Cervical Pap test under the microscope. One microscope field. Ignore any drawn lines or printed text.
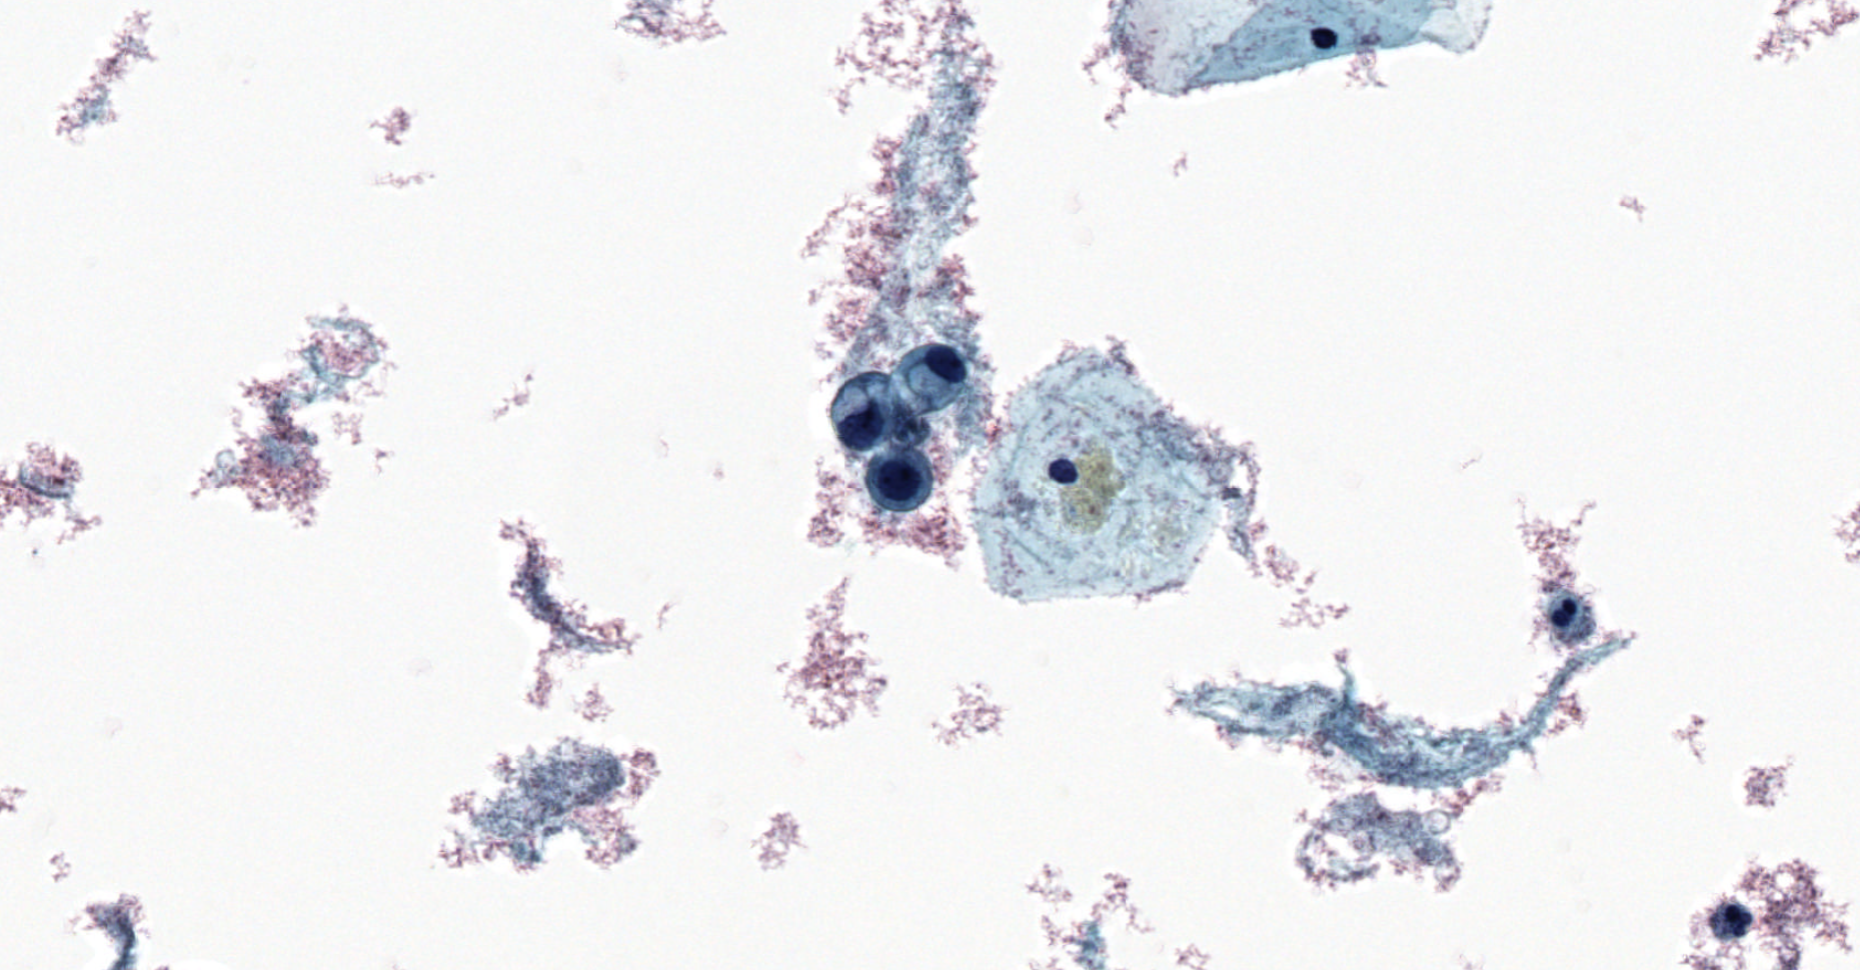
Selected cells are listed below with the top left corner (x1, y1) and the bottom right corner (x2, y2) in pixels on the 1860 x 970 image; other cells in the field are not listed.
Superficial squamous cell(s) at x1=986, y1=335, x2=1289, y2=622
Superficial squamous cell(s) at x1=1108, y1=7, x2=1600, y2=158